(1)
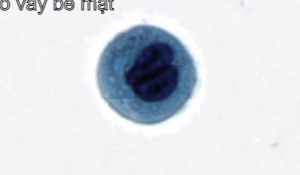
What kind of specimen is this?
Cervical cytology, Papanicolaou stain.
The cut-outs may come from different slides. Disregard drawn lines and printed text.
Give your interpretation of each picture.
Seen here: ASC-H (category: epithelial cell abnormality, squamous).
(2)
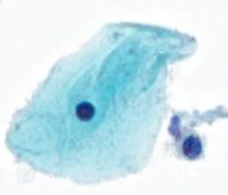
Seen here: superficial squamous cell(s) (category: normal cellular component).